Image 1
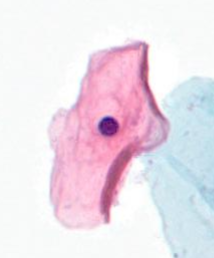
Pap test, light microscopy.
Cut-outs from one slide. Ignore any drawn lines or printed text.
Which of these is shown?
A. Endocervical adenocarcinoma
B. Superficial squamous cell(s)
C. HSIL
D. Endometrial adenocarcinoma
B. Superficial squamous cell(s)
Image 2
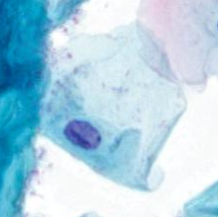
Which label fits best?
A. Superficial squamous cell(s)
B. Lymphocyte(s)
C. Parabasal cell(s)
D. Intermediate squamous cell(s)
D. Intermediate squamous cell(s)